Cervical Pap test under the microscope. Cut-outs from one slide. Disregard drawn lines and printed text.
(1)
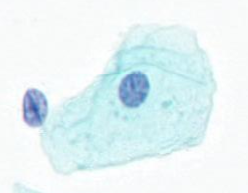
Finding: intermediate squamous cell(s)
Category: normal cellular component
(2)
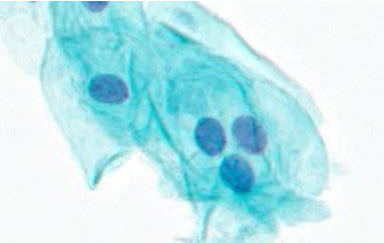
Finding: intermediate squamous cell(s)
Category: normal cellular component
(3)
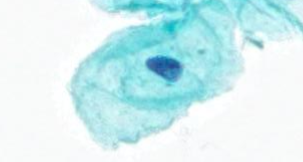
Finding: intermediate squamous cell(s)
Category: normal cellular component